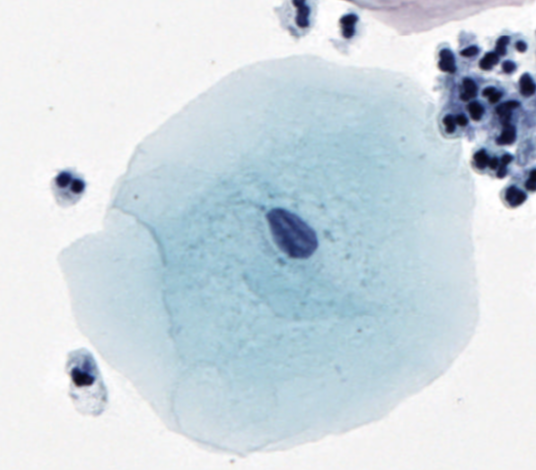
Cervical Pap test under the microscope.
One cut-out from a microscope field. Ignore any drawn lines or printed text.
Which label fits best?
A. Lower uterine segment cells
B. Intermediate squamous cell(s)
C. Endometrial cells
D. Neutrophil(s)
B. Intermediate squamous cell(s)